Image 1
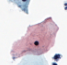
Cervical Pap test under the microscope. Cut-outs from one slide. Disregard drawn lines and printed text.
The finding here is superficial squamous cell(s).
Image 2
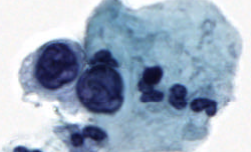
ASC-H.
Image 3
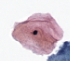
This shows superficial squamous cell(s).
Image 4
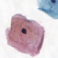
The finding here is superficial squamous cell(s).
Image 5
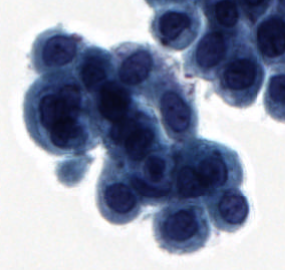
HSIL.